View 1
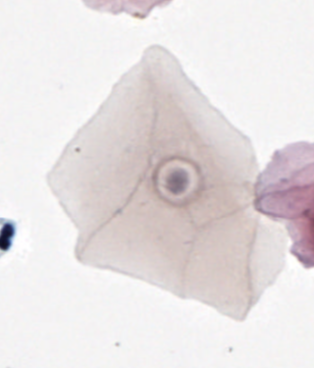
Cervical cytology, Papanicolaou stain.
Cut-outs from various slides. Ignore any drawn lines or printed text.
{"finding": "superficial squamous cell(s)", "category": "normal cellular component"}
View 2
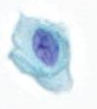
{"finding": "HSV-infected cell(s)", "category": "organism"}
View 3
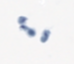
{"finding": "Trichomonas vaginalis", "category": "organism"}
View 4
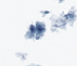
{"finding": "Trichomonas vaginalis", "category": "organism"}
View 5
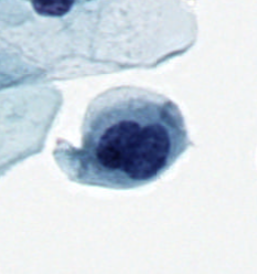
{"finding": "ASC-H", "category": "epithelial cell abnormality, squamous"}
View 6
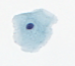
{"finding": "superficial squamous cell(s)", "category": "normal cellular component"}